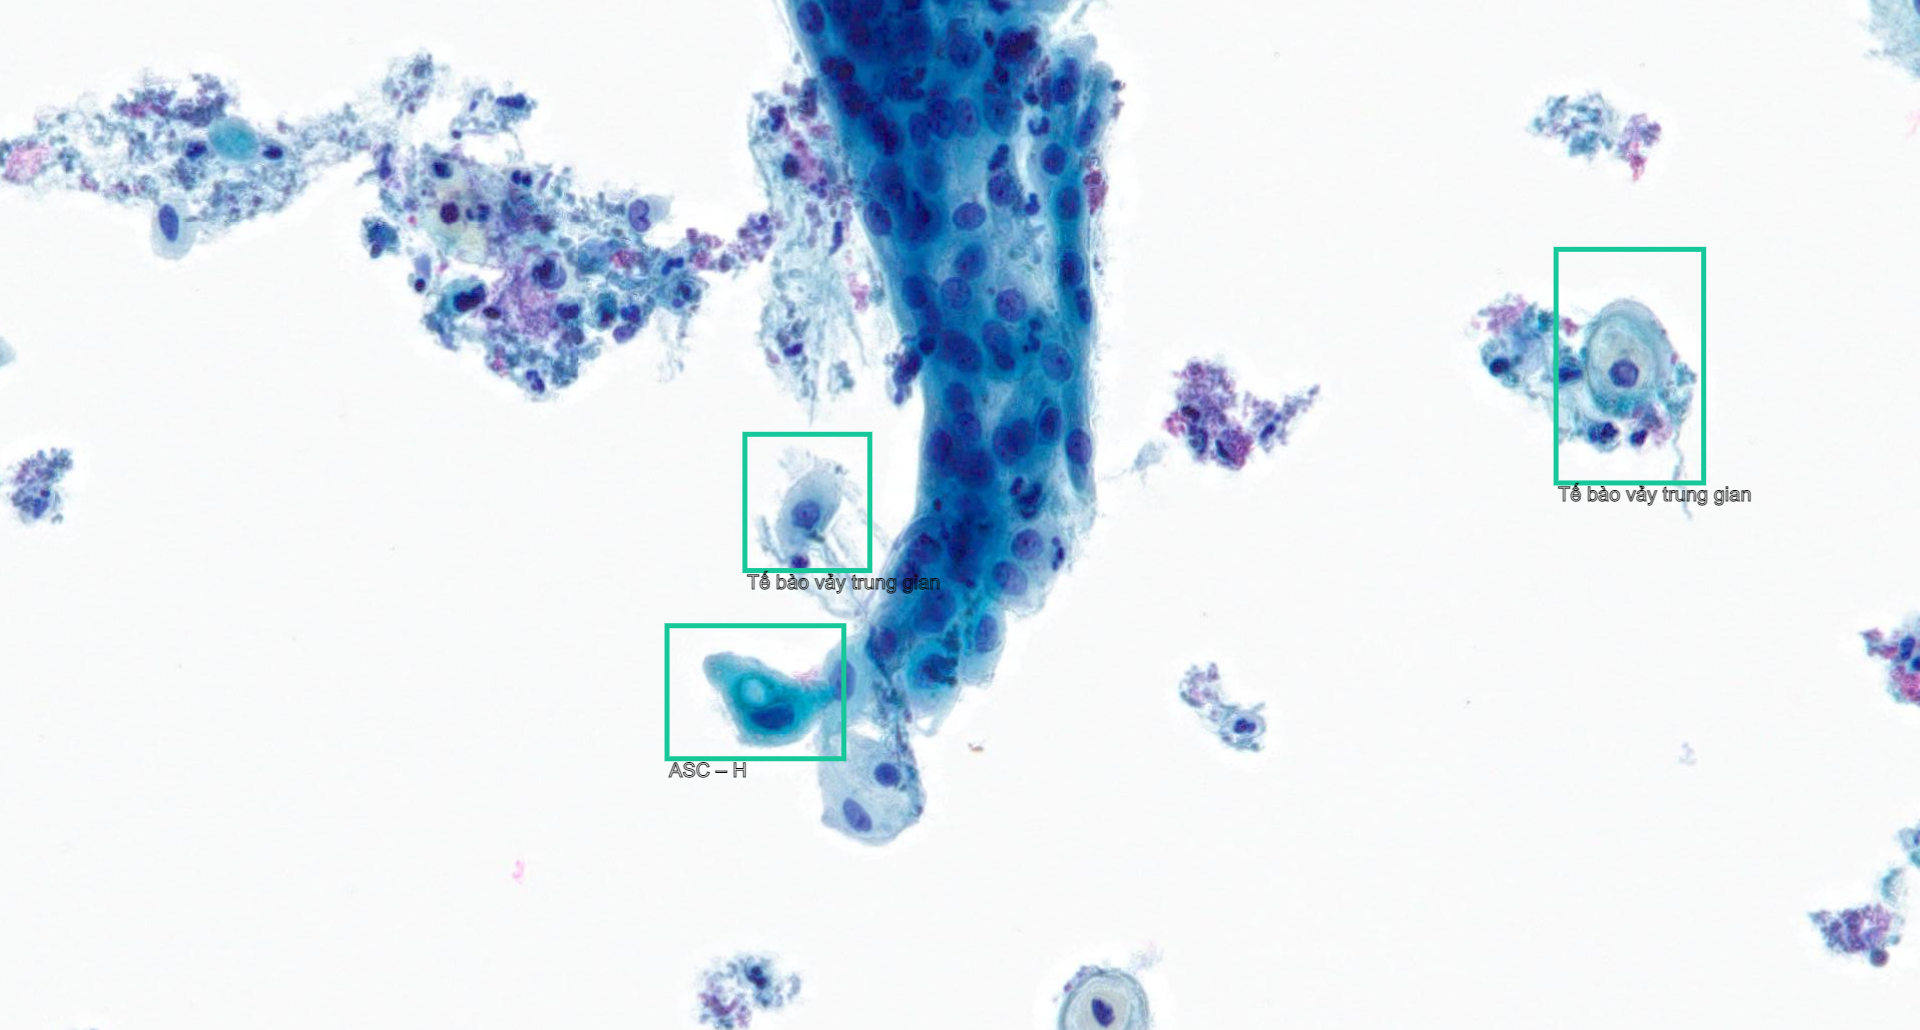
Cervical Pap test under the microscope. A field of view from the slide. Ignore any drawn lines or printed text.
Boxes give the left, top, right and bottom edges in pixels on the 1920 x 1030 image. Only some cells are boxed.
- left=745, top=434, right=870, bottom=571: intermediate squamous cell(s)
- left=800, top=720, right=962, bottom=885: intermediate squamous cell(s)
- left=1556, top=249, right=1704, bottom=483: intermediate squamous cell(s)